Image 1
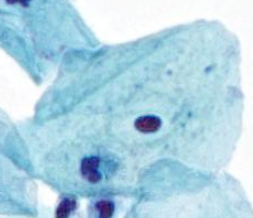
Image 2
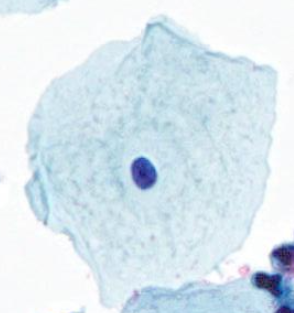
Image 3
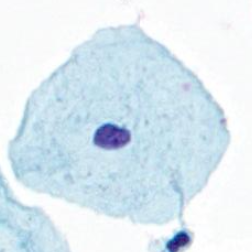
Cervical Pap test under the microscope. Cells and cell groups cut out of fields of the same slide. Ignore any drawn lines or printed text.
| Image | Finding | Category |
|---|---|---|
| 1 | superficial squamous cell(s) | normal cellular component |
| 2 | superficial squamous cell(s) | normal cellular component |
| 3 | intermediate squamous cell(s) | normal cellular component |